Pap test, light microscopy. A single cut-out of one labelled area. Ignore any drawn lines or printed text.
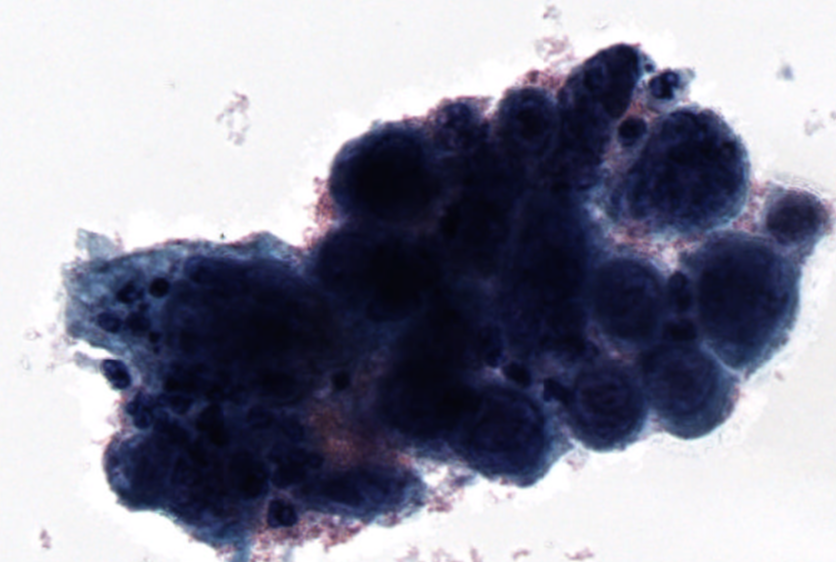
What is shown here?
Interpretation: HSV-infected cell(s).